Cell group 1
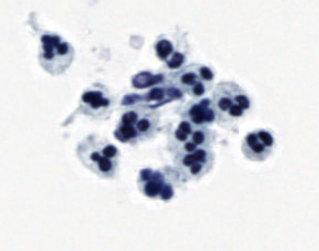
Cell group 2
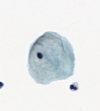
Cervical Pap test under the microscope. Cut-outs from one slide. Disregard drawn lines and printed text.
Cell group 1: neutrophil(s)
Cell group 2: superficial squamous cell(s)